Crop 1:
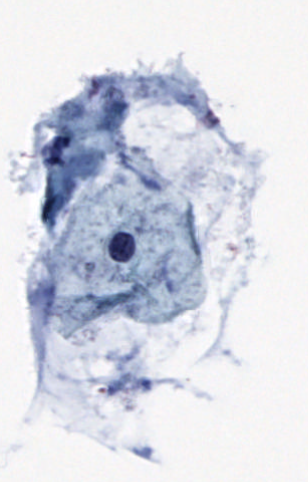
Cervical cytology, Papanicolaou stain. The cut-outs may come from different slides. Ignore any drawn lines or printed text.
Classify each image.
This shows intermediate squamous cell(s).
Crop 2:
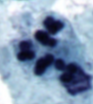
This shows neutrophil(s).
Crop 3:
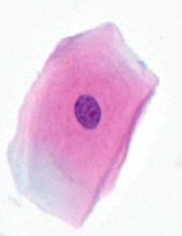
Interpretation: superficial squamous cell(s).
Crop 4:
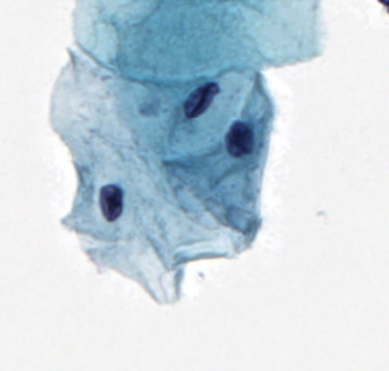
Interpretation: intermediate squamous cell(s).
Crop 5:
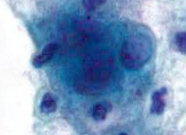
Seen here: atypical squamous cells, cannot exclude HSIL (ASC-H) (category: epithelial cell abnormality, squamous).
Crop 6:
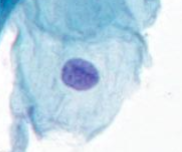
Intermediate squamous cell(s). Category: normal cellular component.
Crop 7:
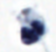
Interpretation: neutrophil(s).
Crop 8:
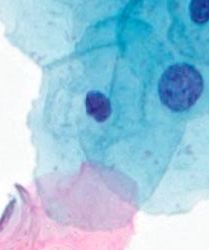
This shows intermediate squamous cell(s).